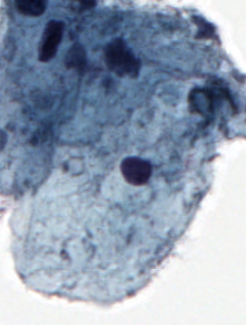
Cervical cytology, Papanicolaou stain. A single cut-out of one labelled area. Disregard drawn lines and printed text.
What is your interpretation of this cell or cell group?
Read as intermediate squamous cell(s).